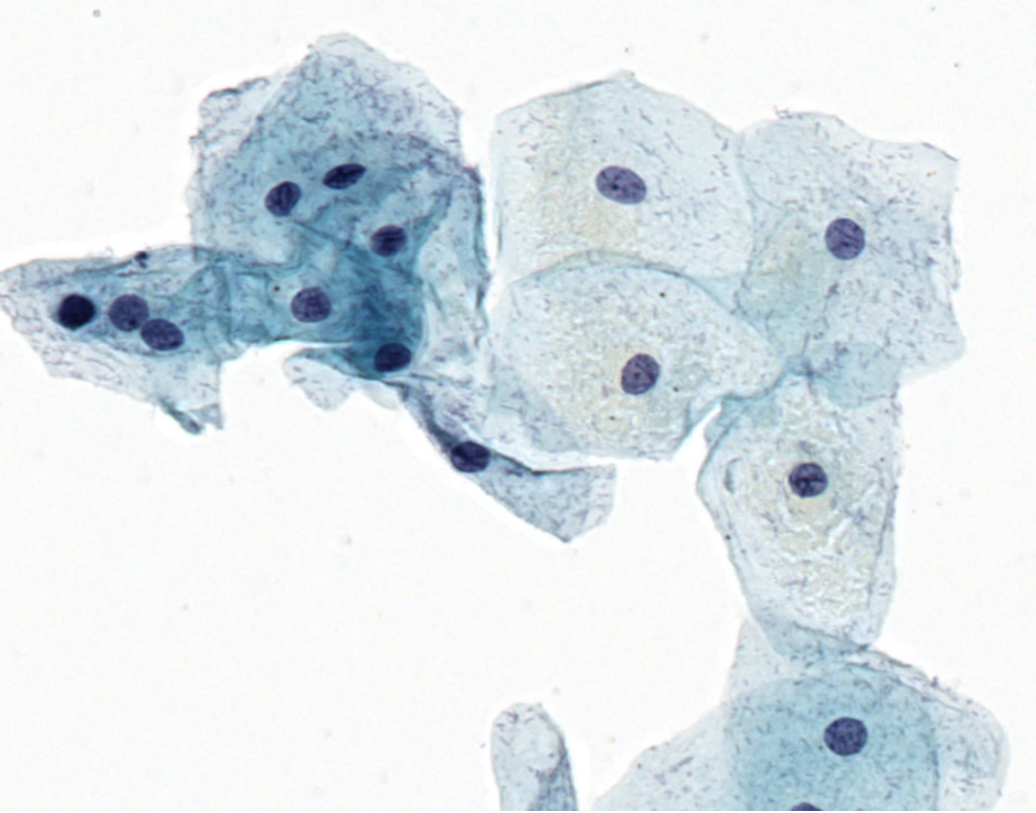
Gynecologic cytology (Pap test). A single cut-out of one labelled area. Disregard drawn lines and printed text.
The finding here is intermediate squamous cell(s).